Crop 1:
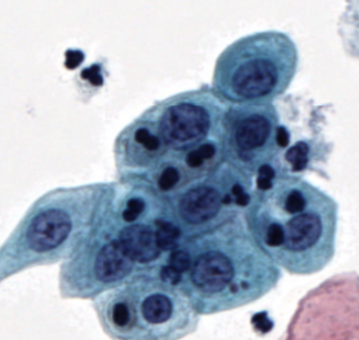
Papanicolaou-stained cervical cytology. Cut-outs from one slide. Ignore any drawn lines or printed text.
Interpretation: squamous metaplasia.
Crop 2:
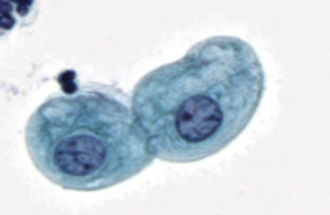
Read as squamous metaplasia.